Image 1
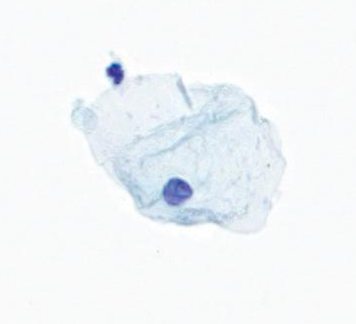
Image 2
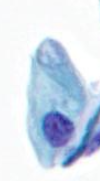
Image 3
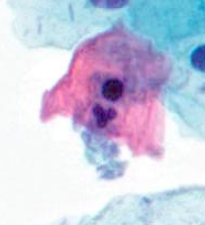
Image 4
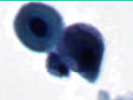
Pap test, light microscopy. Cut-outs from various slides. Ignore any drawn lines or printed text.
Image 1: intermediate squamous cell(s)
Image 2: squamous metaplasia
Image 3: superficial squamous cell(s)
Image 4: basal cell(s)